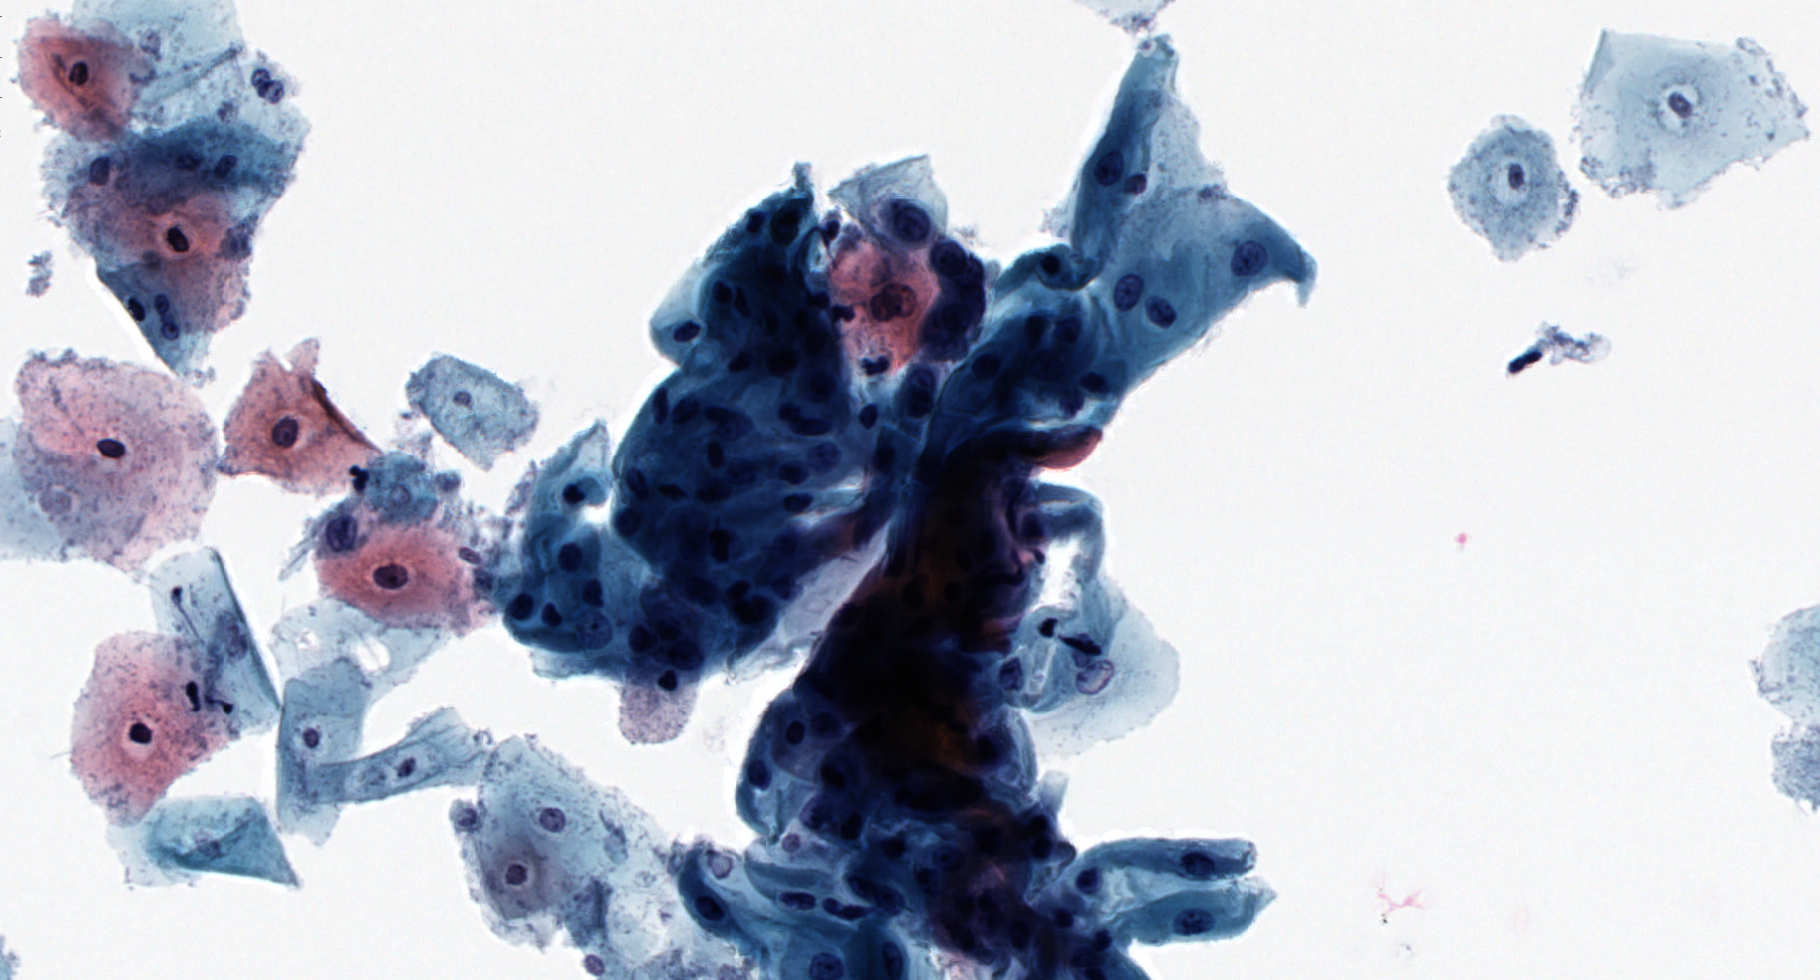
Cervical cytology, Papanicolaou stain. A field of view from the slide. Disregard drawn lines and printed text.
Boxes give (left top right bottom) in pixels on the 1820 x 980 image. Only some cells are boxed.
- (1 601 301 872): squamous cell(s) with a perinuclear halo
- (1546 2 1819 256): squamous cell(s) with a perinuclear halo